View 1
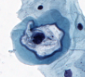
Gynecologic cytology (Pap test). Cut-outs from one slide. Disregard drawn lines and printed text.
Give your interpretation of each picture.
Seen here: low-grade squamous intraepithelial lesion (LSIL) (category: epithelial cell abnormality, squamous).
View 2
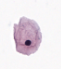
Superficial squamous cell(s).